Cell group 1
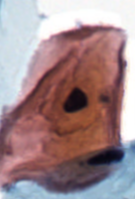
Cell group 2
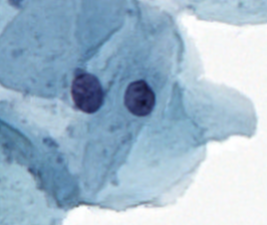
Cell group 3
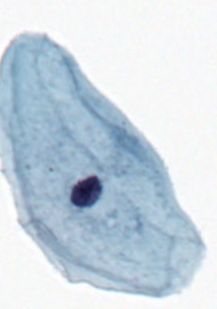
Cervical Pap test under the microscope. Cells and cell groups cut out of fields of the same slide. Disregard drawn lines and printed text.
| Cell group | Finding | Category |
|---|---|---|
| 1 | superficial squamous cell(s) | normal cellular component |
| 2 | intermediate squamous cell(s) | normal cellular component |
| 3 | intermediate squamous cell(s) | normal cellular component |